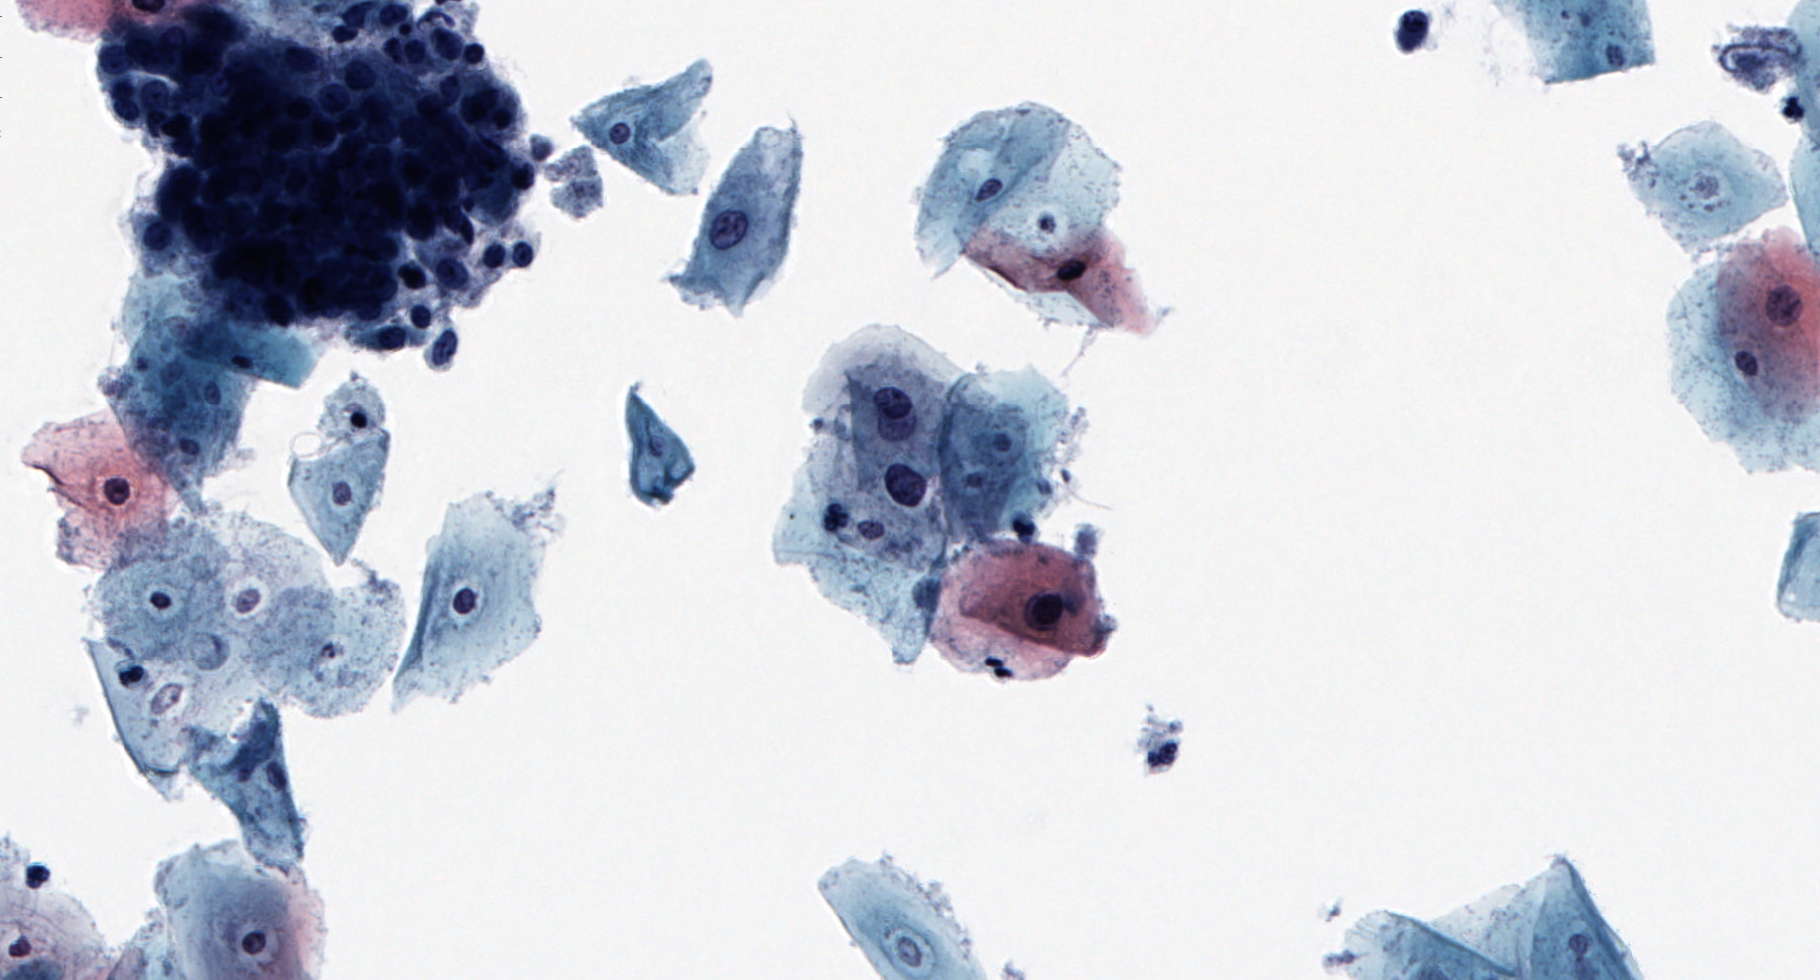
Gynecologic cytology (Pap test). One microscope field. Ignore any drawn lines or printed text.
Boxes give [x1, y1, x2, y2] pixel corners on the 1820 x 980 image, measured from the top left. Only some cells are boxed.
- [49, 0, 612, 398]: endometrial cells